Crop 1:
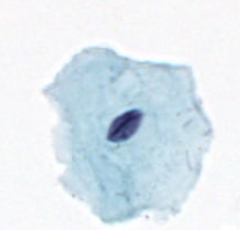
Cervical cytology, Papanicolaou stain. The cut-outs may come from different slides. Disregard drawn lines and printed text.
This shows intermediate squamous cell(s).
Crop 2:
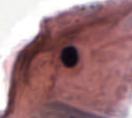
Superficial squamous cell(s).
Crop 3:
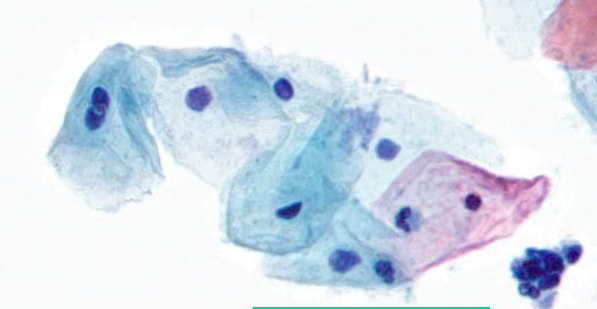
Read as superficial squamous cell(s).
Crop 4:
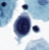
ASC-H. Category: epithelial cell abnormality, squamous.